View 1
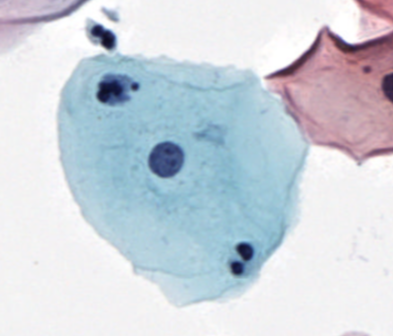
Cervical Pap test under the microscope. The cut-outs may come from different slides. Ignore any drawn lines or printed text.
The finding here is intermediate squamous cell(s).
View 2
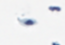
This shows endocervical cell(s).
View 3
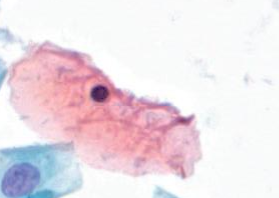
Superficial squamous cell(s).
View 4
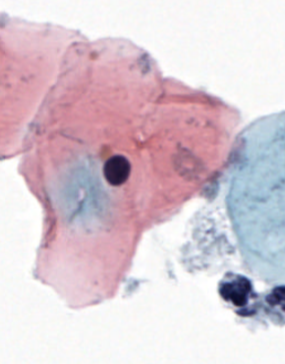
Read as superficial squamous cell(s).
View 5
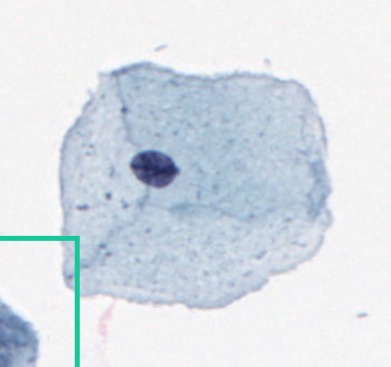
Read as intermediate squamous cell(s).
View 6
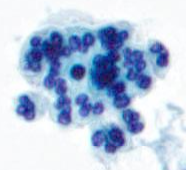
Neutrophil(s).
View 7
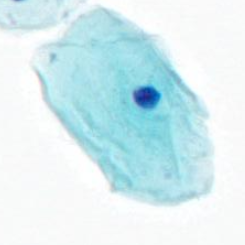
This shows intermediate squamous cell(s).
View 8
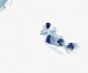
Neutrophil(s).